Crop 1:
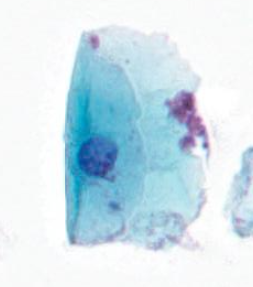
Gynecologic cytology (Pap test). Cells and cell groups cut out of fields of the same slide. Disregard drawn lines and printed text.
Intermediate squamous cell(s).
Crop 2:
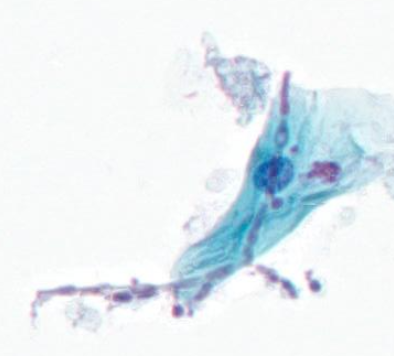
Read as Candida spp.
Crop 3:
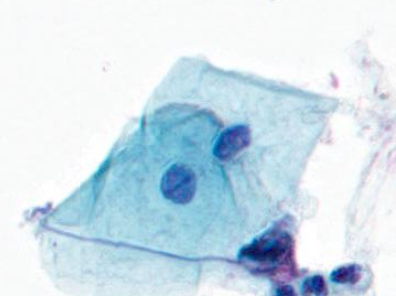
Intermediate squamous cell(s). Category: normal cellular component.
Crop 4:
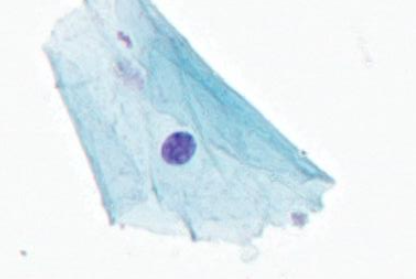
Intermediate squamous cell(s).
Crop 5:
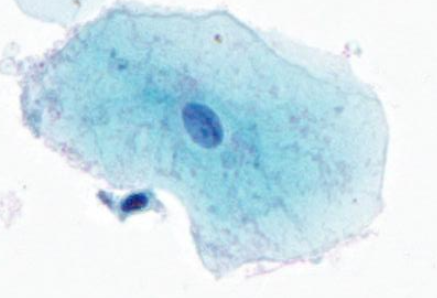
The finding here is intermediate squamous cell(s).
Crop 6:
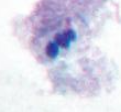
Read as neutrophil(s).